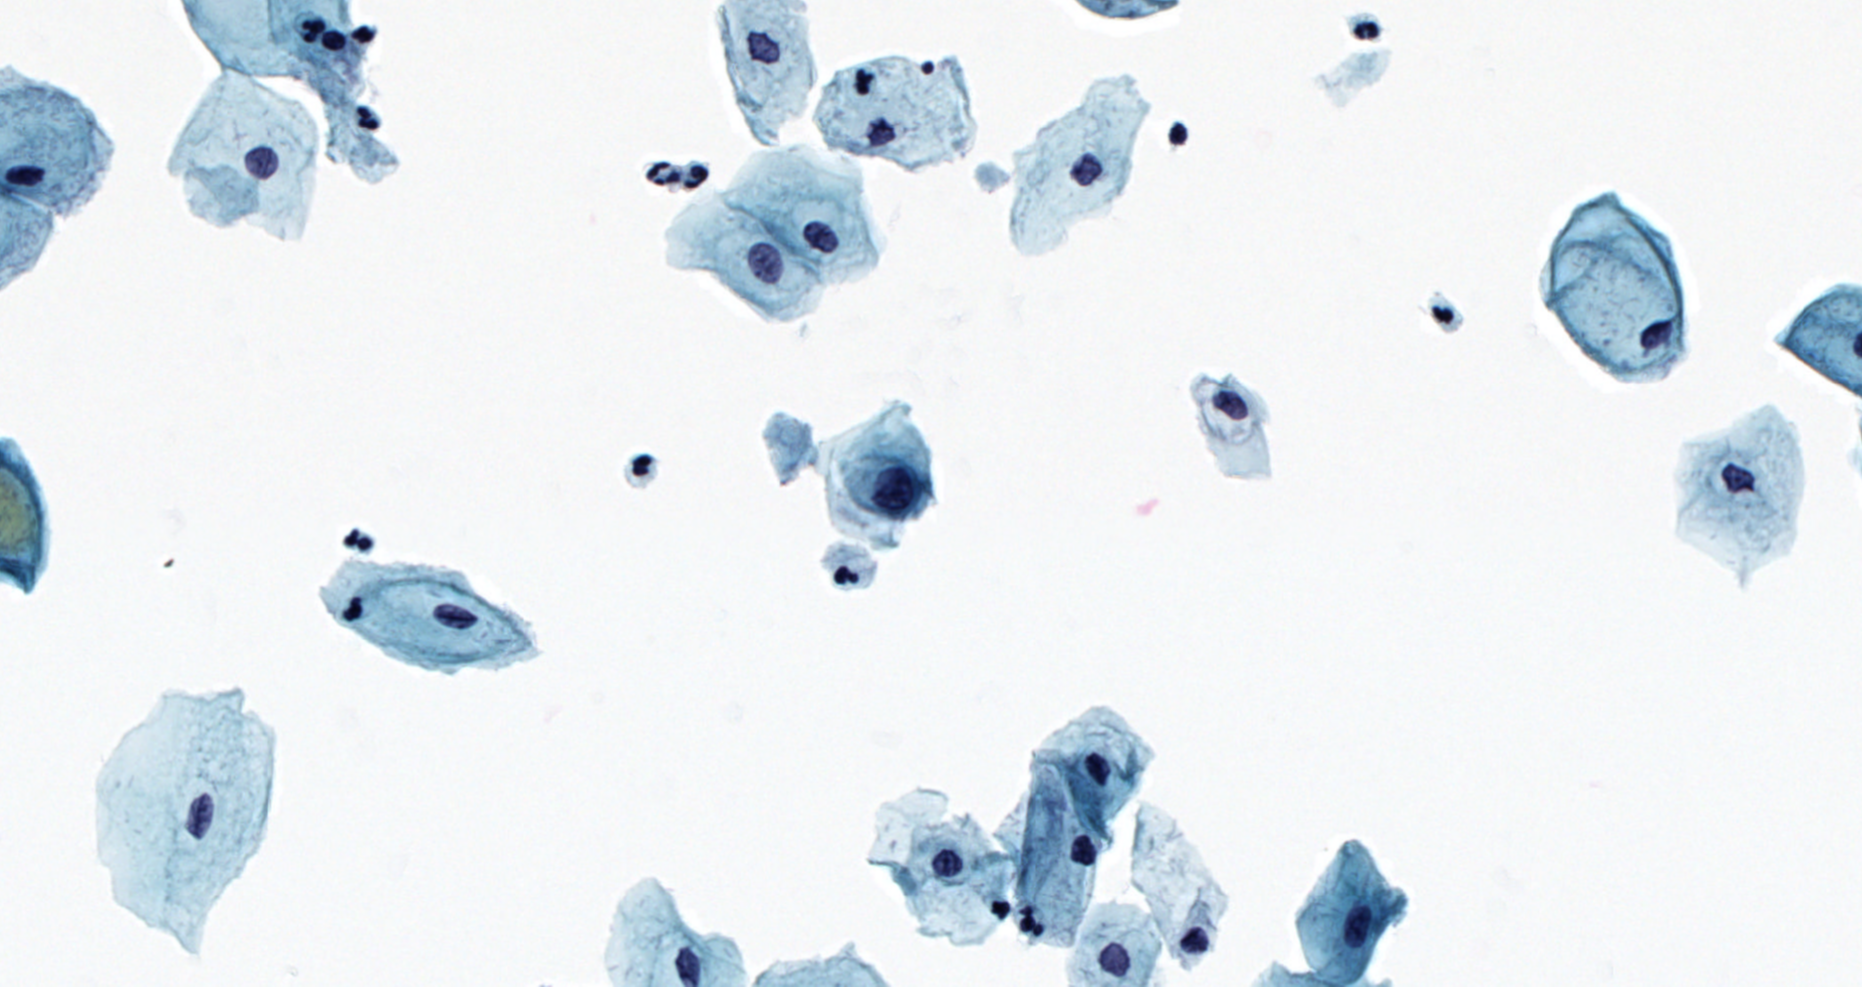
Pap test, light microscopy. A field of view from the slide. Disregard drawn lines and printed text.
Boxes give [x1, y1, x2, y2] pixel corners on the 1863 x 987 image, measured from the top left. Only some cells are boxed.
Intermediate squamous cell(s) at [22, 523, 302, 987]
Intermediate squamous cell(s) at [120, 66, 365, 260]
Intermediate squamous cell(s) at [309, 523, 604, 722]
Intermediate squamous cell(s) at [635, 131, 935, 361]
Intermediate squamous cell(s) at [749, 385, 981, 619]
Intermediate squamous cell(s) at [847, 646, 1248, 987]
Intermediate squamous cell(s) at [983, 72, 1167, 287]
Intermediate squamous cell(s) at [1283, 821, 1456, 987]